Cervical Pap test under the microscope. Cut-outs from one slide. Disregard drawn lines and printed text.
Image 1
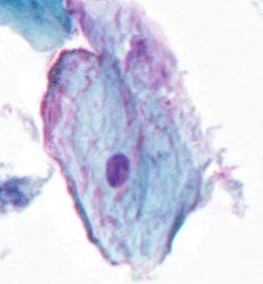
Superficial squamous cell(s).
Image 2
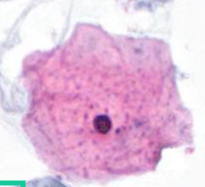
Superficial squamous cell(s). Category: normal cellular component.
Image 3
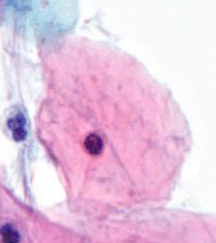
Read as superficial squamous cell(s).
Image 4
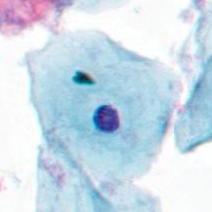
The finding here is superficial squamous cell(s).
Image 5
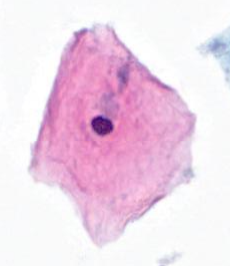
Superficial squamous cell(s). Category: normal cellular component.
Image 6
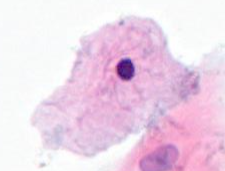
This shows superficial squamous cell(s).